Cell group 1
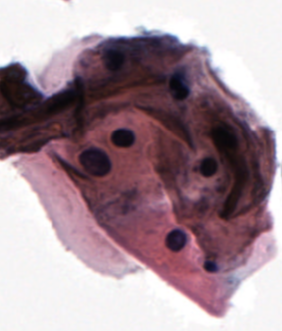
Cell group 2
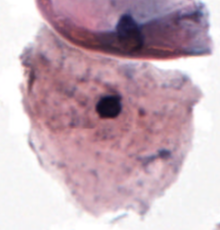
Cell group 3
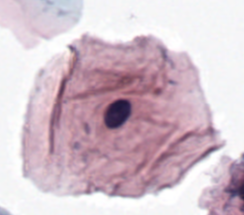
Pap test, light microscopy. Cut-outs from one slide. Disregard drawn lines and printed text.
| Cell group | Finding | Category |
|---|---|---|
| 1 | superficial squamous cell(s) | normal cellular component |
| 2 | superficial squamous cell(s) | normal cellular component |
| 3 | superficial squamous cell(s) | normal cellular component |